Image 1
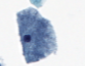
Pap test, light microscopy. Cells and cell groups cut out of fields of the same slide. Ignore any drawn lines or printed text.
{"finding": "Gardnerella vaginalis", "category": "organism"}
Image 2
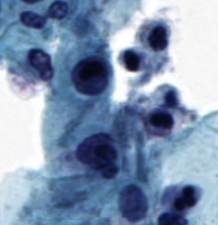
{"finding": "squamous metaplasia", "category": "non-neoplastic finding"}